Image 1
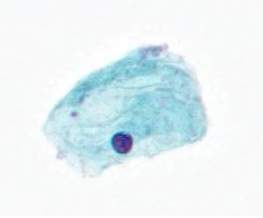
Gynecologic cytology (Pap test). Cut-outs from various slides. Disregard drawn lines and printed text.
Superficial squamous cell(s).
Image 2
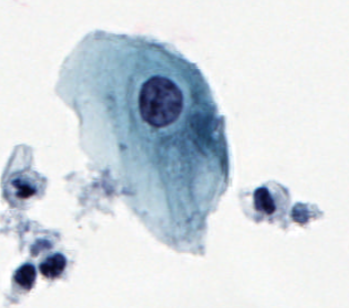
Intermediate squamous cell(s).
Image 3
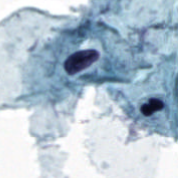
Seen here: superficial squamous cell(s) (category: normal cellular component).
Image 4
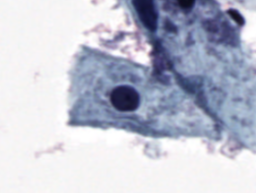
This shows superficial squamous cell(s).
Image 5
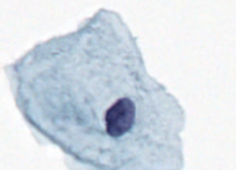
Intermediate squamous cell(s).
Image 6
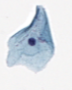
Read as intermediate squamous cell(s).
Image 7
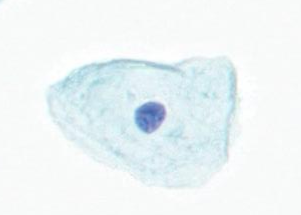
Intermediate squamous cell(s).
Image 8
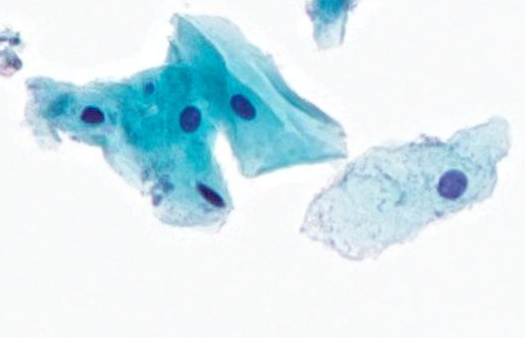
Seen here: intermediate squamous cell(s) (category: normal cellular component).